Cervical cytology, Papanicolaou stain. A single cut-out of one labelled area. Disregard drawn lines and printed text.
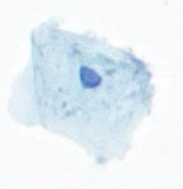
{"finding": "intermediate squamous cell(s)", "category": "normal cellular component"}